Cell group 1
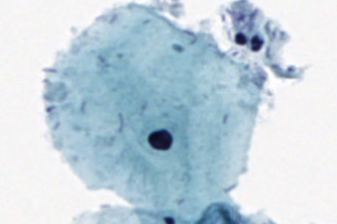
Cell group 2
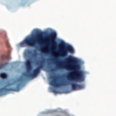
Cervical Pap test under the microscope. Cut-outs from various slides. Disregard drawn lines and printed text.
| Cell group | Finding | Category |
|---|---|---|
| 1 | superficial squamous cell(s) | normal cellular component |
| 2 | endocervical glandular cell(s) | normal cellular component |